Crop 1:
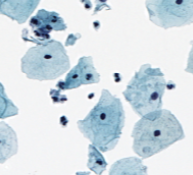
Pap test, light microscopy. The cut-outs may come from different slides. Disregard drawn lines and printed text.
The finding here is intermediate squamous cell(s).
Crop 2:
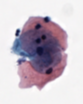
Interpretation: superficial squamous cell(s).
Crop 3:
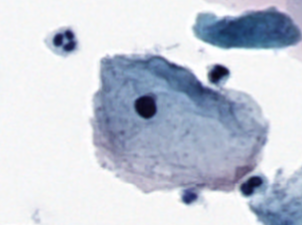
Superficial squamous cell(s).
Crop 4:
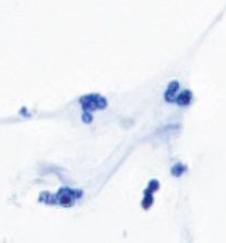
The finding here is polymorphonuclear neutrophil(s).